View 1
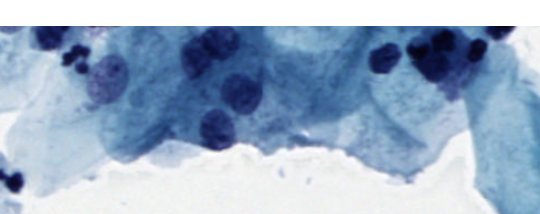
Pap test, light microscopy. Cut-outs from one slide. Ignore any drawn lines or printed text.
Read as intermediate squamous cell(s).
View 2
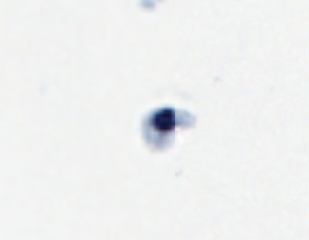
Interpretation: polymorphonuclear neutrophil(s).
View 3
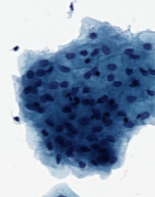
Seen here: intermediate squamous cell(s) (category: normal cellular component).
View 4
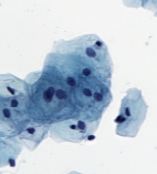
Interpretation: intermediate squamous cell(s).